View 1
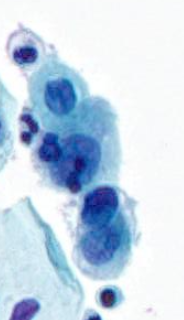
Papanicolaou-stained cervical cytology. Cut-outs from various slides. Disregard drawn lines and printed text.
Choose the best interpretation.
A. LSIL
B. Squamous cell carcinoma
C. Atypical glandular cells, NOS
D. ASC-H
D. ASC-H
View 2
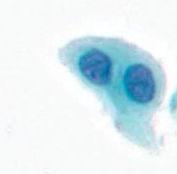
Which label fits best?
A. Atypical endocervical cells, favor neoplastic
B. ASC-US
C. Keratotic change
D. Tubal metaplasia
B. ASC-US
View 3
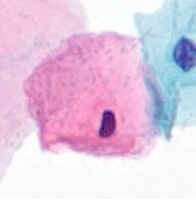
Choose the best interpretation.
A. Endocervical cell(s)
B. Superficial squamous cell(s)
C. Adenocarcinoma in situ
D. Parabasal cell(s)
B. Superficial squamous cell(s)